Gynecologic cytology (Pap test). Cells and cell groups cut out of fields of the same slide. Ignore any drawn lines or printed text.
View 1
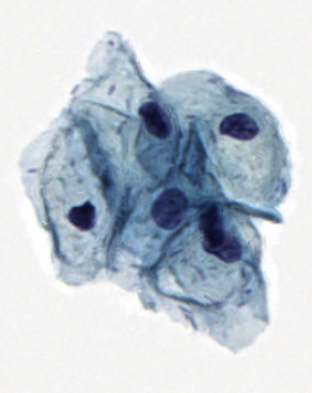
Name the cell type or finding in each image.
This shows intermediate squamous cell(s).
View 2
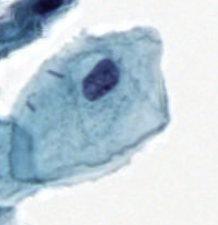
Seen here: intermediate squamous cell(s) (category: normal cellular component).
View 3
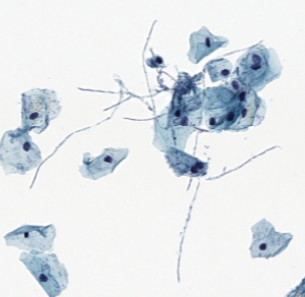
Seen here: fungal organisms morphologically consistent with Candida spp. (category: organism).
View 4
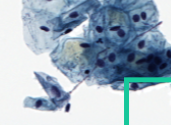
This shows fungal organisms morphologically consistent with Candida spp.
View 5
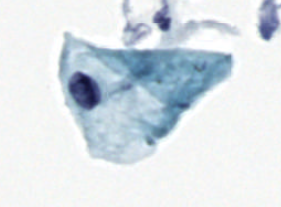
Interpretation: intermediate squamous cell(s).
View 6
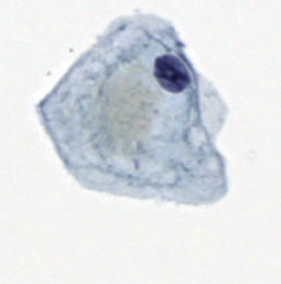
Intermediate squamous cell(s).
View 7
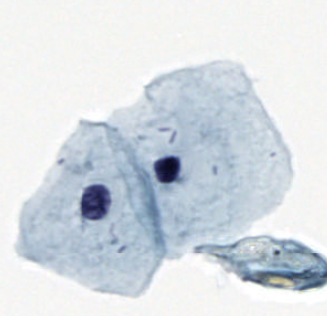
Intermediate squamous cell(s).
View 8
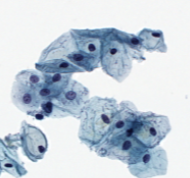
Seen here: intermediate squamous cell(s) (category: normal cellular component).